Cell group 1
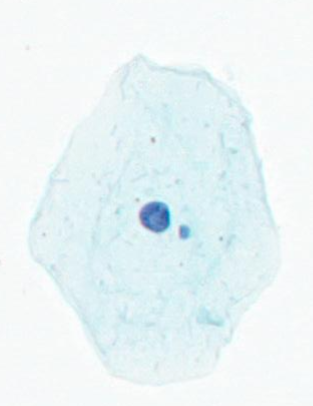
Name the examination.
Cervical cytology, Papanicolaou stain.
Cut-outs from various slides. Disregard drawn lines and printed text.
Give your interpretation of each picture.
Superficial squamous cell(s). Category: normal cellular component.
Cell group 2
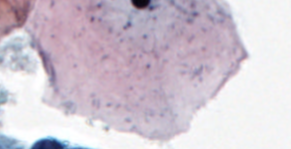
Read as superficial squamous cell(s).
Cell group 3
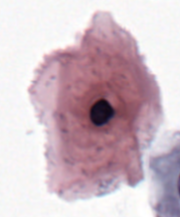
The finding here is superficial squamous cell(s).
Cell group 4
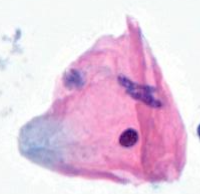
The finding here is superficial squamous cell(s).
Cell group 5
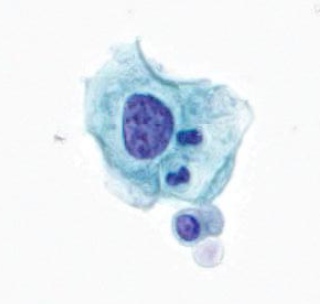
Interpretation: LSIL.
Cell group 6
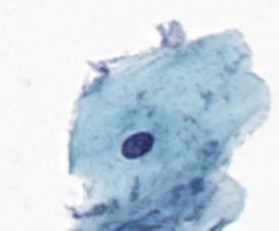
The finding here is intermediate squamous cell(s).